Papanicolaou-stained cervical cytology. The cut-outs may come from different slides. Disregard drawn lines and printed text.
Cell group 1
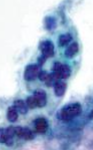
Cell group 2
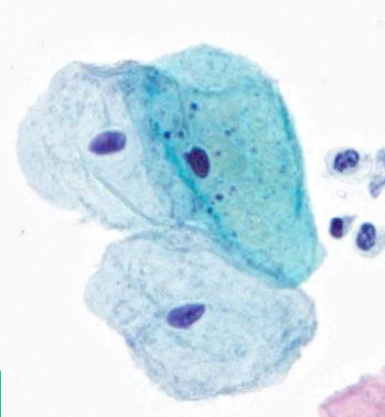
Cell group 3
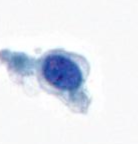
Cell group 1: polymorphonuclear neutrophil(s)
Cell group 2: intermediate squamous cell(s)
Cell group 3: high-grade squamous intraepithelial lesion (HSIL)